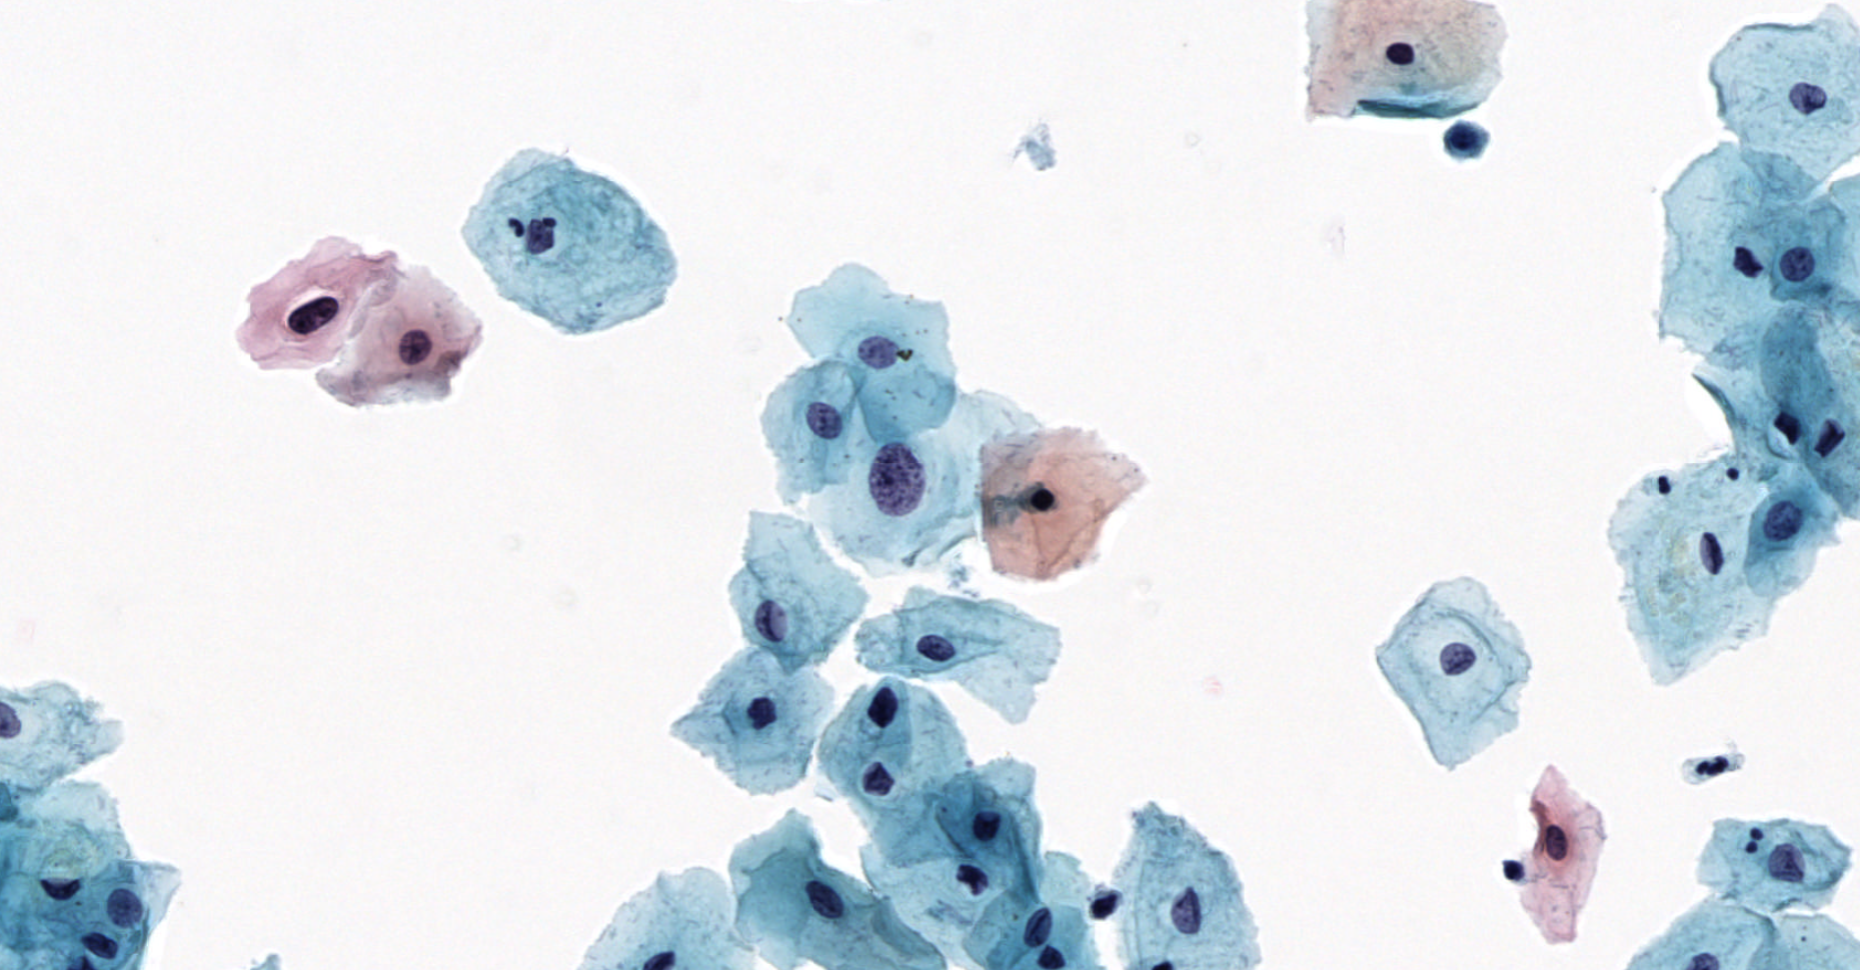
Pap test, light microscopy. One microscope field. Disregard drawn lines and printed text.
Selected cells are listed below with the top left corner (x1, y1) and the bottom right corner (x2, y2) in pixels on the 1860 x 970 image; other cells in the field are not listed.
Atypical squamous cells of undetermined significance (ASC-US) at x1=218, y1=234, x2=435, y2=395
Atypical squamous cells of undetermined significance (ASC-US) at x1=784, y1=355, x2=1110, y2=574
Intermediate squamous cell(s) at x1=1342, y1=546, x2=1662, y2=804
Squamous metaplasia at x1=1422, y1=106, x2=1517, y2=177
Intermediate squamous cell(s) at x1=1600, y1=1, x2=1860, y2=228